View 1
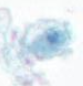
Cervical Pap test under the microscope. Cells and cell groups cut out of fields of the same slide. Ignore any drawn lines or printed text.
{"finding": "Trichomonas vaginalis", "category": "organism"}
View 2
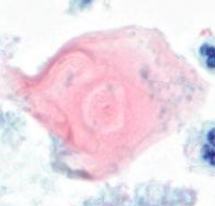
{"finding": "keratotic change", "category": "non-neoplastic finding"}
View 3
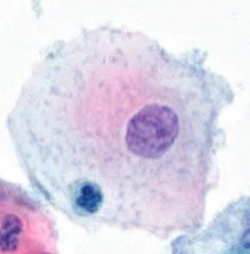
{"finding": "keratotic change", "category": "non-neoplastic finding"}
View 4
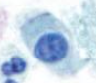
{"finding": "tubal metaplasia", "category": "non-neoplastic finding"}
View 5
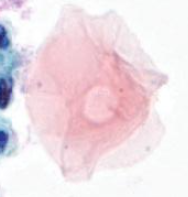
{"finding": "superficial squamous cell(s)", "category": "normal cellular component"}